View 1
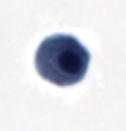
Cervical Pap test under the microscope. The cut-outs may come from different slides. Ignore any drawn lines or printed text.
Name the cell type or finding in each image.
This shows basal cell(s).
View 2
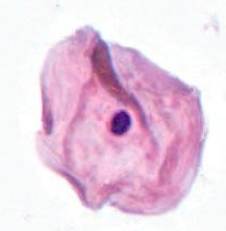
The finding here is superficial squamous cell(s).
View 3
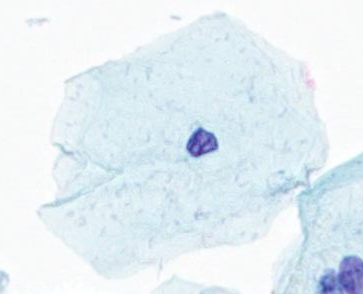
Interpretation: atypical squamous cells of undetermined significance (ASC-US).
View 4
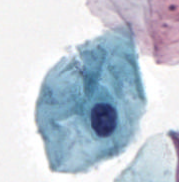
This shows intermediate squamous cell(s).
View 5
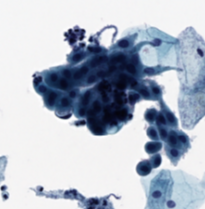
Squamous metaplasia.
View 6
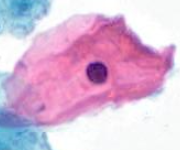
Interpretation: superficial squamous cell(s).